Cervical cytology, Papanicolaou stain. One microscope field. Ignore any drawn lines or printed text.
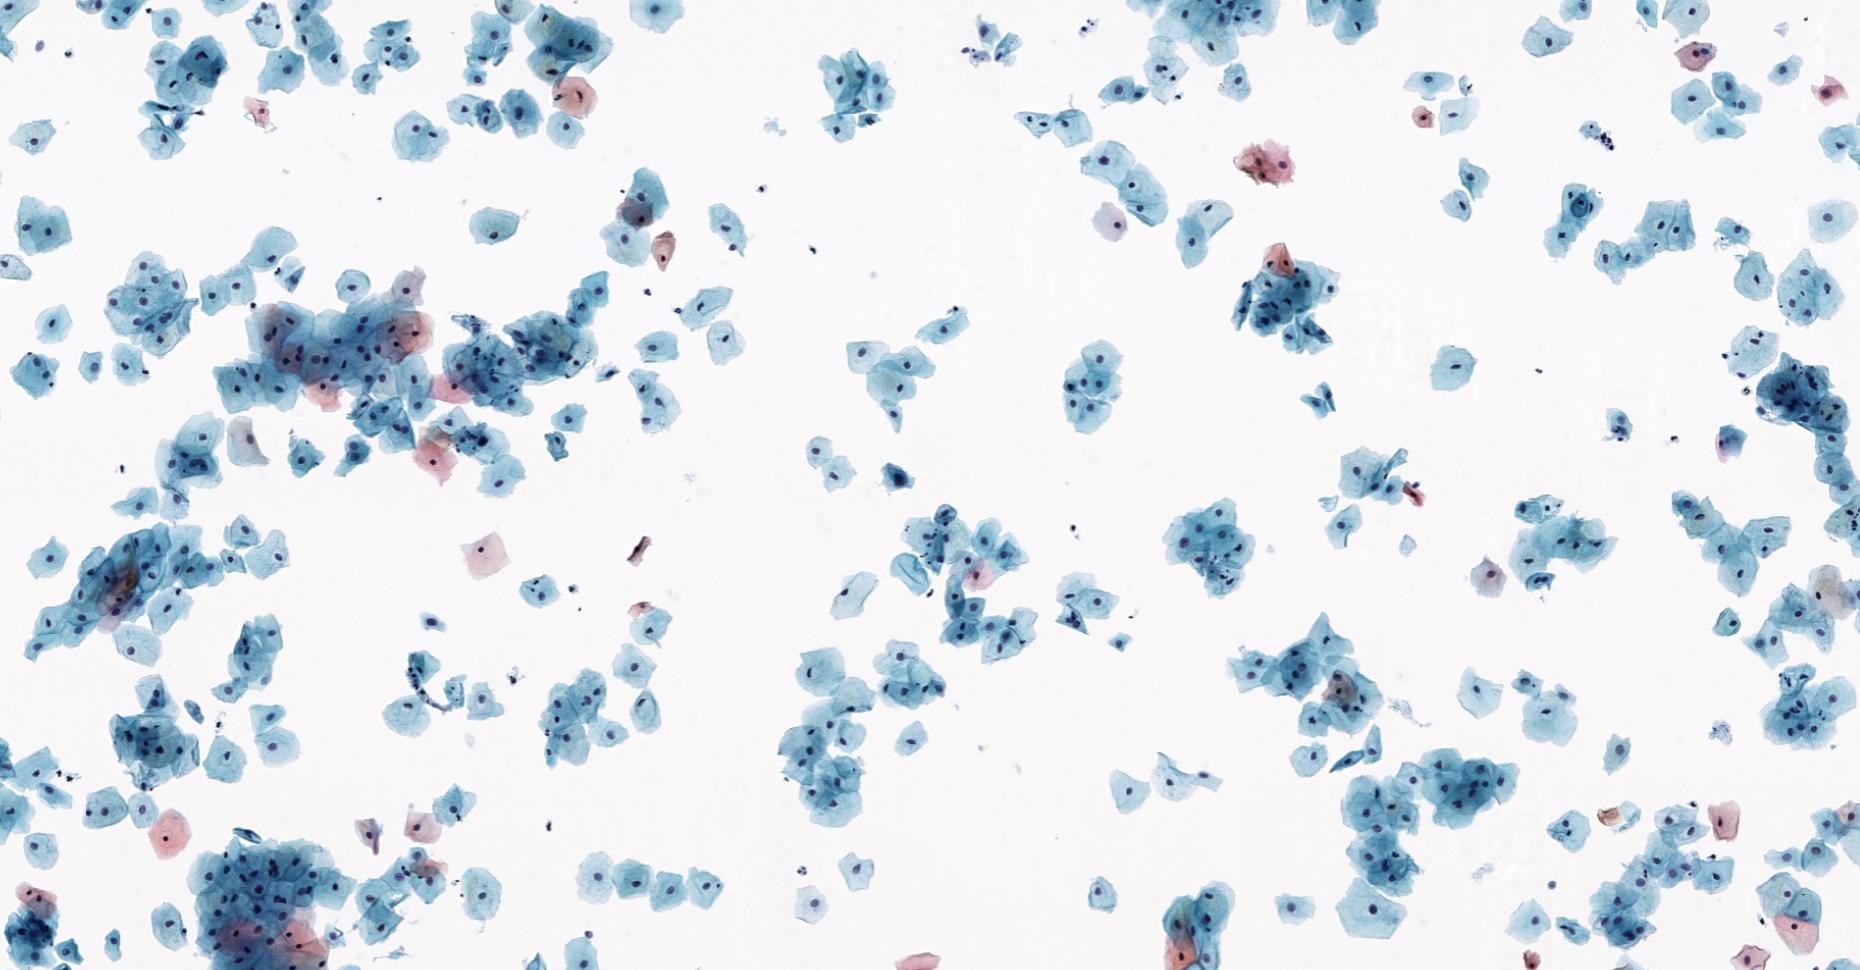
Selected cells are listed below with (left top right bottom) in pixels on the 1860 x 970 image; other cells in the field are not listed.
Atypical squamous cells of undetermined significance (ASC-US) at (848 431 955 519)